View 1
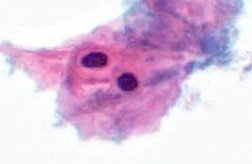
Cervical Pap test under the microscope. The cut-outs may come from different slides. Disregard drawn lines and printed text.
{"finding": "ASC-US", "category": "epithelial cell abnormality, squamous"}
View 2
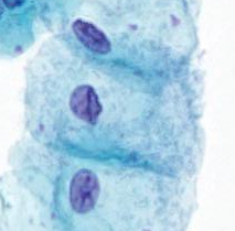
{"finding": "Gardnerella vaginalis", "category": "organism"}